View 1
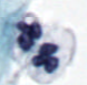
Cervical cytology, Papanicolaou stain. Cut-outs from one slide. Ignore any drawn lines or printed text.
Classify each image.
This shows neutrophil(s).
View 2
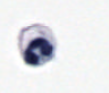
Neutrophil(s).
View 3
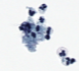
This shows neutrophil(s).